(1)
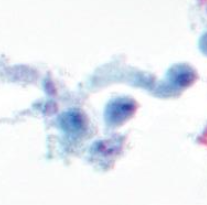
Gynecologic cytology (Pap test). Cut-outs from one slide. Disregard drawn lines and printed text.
{"finding": "Trichomonas vaginalis", "category": "organism"}
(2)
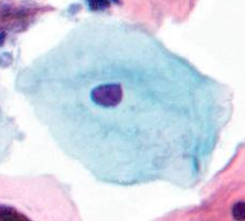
{"finding": "intermediate squamous cell(s)", "category": "normal cellular component"}
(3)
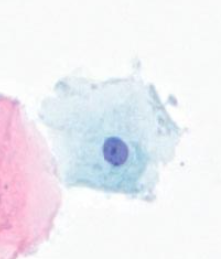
{"finding": "intermediate squamous cell(s)", "category": "normal cellular component"}
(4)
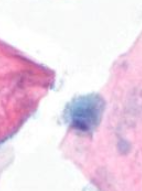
{"finding": "Trichomonas vaginalis", "category": "organism"}
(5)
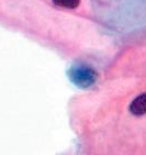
{"finding": "Trichomonas vaginalis", "category": "organism"}
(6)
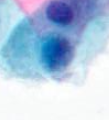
{"finding": "Trichomonas vaginalis", "category": "organism"}